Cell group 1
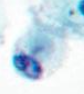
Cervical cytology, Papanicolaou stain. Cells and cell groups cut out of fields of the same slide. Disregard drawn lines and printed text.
{"finding": "Trichomonas vaginalis", "category": "organism"}
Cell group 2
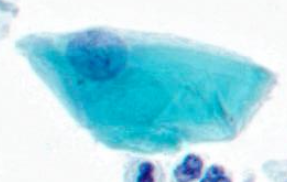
{"finding": "ASC-US", "category": "epithelial cell abnormality, squamous"}
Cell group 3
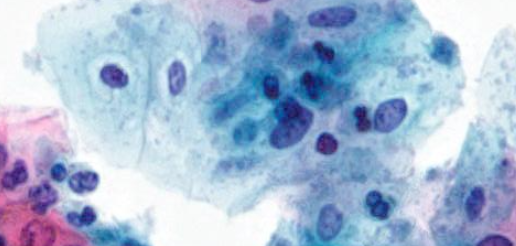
{"finding": "ASC-US", "category": "epithelial cell abnormality, squamous"}